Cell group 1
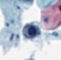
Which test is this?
Pap test, light microscopy.
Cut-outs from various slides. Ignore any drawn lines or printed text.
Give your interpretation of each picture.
Interpretation: basal cell(s).
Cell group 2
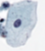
Interpretation: intermediate squamous cell(s).
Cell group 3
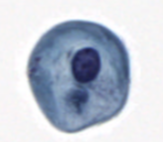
Seen here: ASC-US (category: epithelial cell abnormality, squamous).
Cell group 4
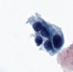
Atypical squamous cells, cannot exclude HSIL (ASC-H).
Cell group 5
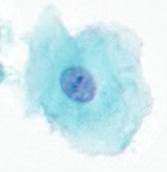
Read as intermediate squamous cell(s).